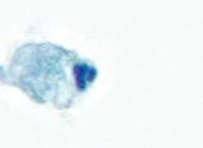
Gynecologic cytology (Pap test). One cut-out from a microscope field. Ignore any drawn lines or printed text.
Finding: polymorphonuclear neutrophil(s)